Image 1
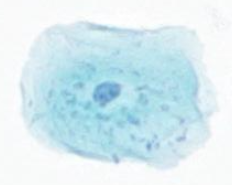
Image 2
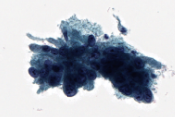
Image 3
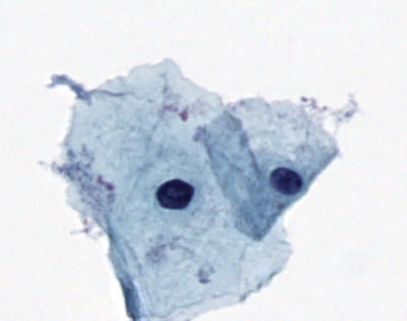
Cervical Pap test under the microscope.
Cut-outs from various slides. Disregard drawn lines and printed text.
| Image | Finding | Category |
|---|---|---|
| 1 | superficial squamous cell(s) | normal cellular component |
| 2 | HSIL | epithelial cell abnormality, squamous |
| 3 | intermediate squamous cell(s) | normal cellular component |